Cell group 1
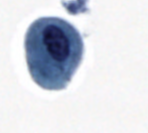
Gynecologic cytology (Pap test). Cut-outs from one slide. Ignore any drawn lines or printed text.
{"finding": "parabasal cell(s)", "category": "normal cellular component"}
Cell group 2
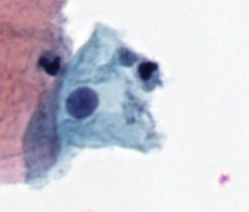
{"finding": "intermediate squamous cell(s)", "category": "normal cellular component"}
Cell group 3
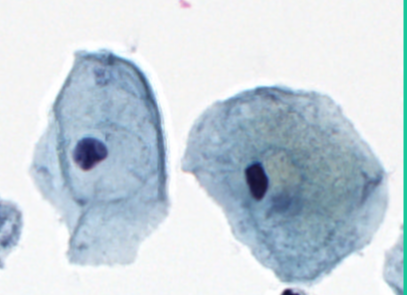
{"finding": "intermediate squamous cell(s)", "category": "normal cellular component"}
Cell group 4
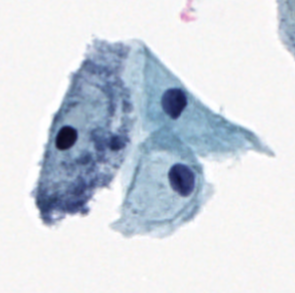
{"finding": "intermediate squamous cell(s)", "category": "normal cellular component"}
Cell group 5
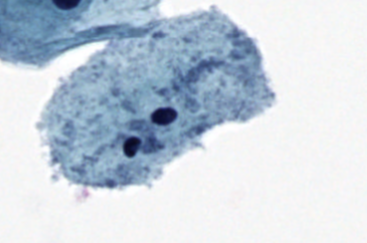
{"finding": "superficial squamous cell(s)", "category": "normal cellular component"}